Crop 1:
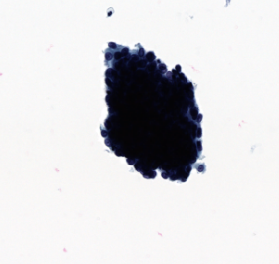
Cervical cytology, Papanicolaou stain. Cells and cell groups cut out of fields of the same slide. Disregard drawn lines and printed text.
Read as ASC-H.
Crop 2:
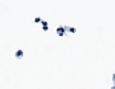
Neutrophil(s).
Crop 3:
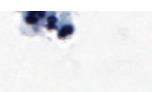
The finding here is neutrophil(s).
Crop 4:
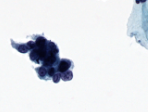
Seen here: high-grade squamous intraepithelial lesion (HSIL) (category: epithelial cell abnormality, squamous).